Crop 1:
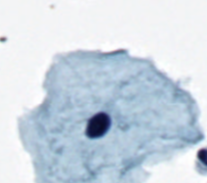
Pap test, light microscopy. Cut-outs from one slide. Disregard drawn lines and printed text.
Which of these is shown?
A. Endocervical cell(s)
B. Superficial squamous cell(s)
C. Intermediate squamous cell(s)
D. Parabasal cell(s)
B. Superficial squamous cell(s)
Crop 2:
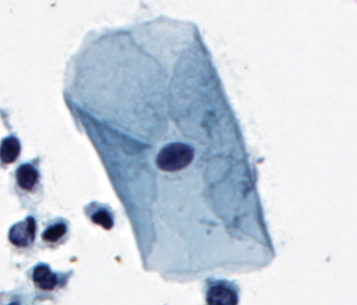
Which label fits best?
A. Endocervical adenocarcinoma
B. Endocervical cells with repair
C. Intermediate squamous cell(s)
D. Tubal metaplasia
C. Intermediate squamous cell(s)
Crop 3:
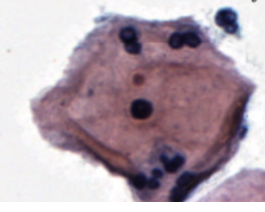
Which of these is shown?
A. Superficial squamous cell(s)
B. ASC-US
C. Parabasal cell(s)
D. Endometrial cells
A. Superficial squamous cell(s)